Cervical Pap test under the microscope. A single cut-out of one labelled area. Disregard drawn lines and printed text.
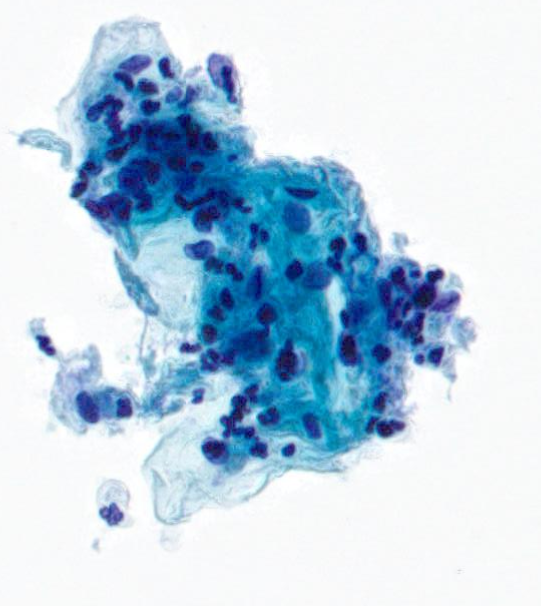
The finding here is neutrophil(s).